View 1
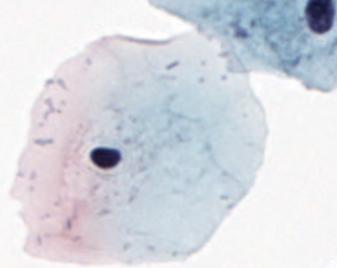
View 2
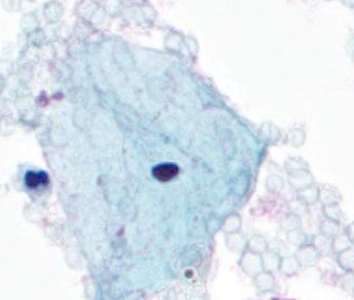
Cervical cytology, Papanicolaou stain.
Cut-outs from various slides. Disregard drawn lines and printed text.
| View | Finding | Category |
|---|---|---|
| 1 | superficial squamous cell(s) | normal cellular component |
| 2 | superficial squamous cell(s) | normal cellular component |